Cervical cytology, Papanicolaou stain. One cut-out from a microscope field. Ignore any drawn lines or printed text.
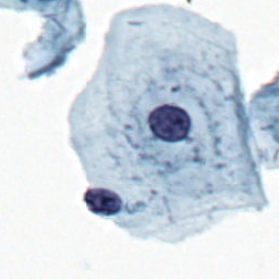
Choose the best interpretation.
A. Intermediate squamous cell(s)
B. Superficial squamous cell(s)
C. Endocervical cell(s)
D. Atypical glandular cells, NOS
A. Intermediate squamous cell(s)